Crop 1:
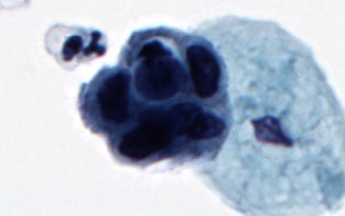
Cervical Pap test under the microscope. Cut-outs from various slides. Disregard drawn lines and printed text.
HSIL.
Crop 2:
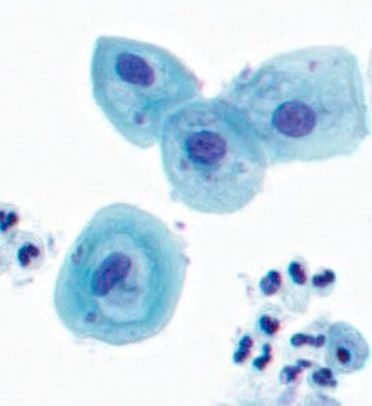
Read as low-grade squamous intraepithelial lesion (LSIL).
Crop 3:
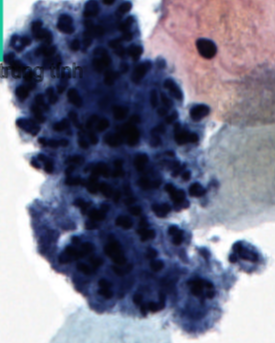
Polymorphonuclear neutrophil(s).